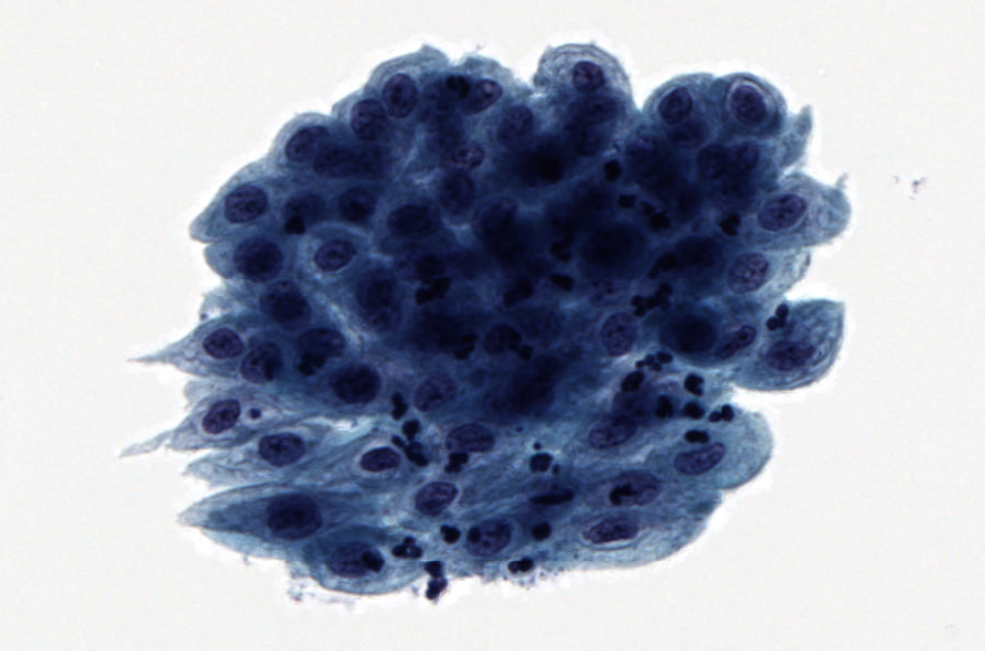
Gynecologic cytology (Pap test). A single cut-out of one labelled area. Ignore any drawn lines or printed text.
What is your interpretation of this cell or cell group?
The finding here is squamous metaplasia.